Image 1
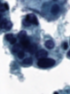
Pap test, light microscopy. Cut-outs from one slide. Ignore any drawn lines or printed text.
Finding: atypical glandular cells, favor neoplastic (AGC-FN)
Category: epithelial cell abnormality, glandular
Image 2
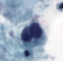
Finding: squamous metaplasia
Category: non-neoplastic finding
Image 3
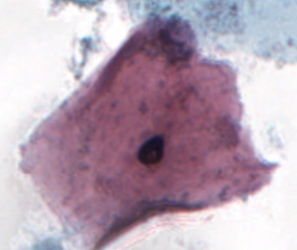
Finding: superficial squamous cell(s)
Category: normal cellular component
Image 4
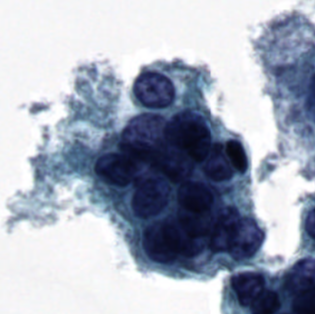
Finding: adenocarcinoma in situ (AIS)
Category: epithelial cell abnormality, glandular
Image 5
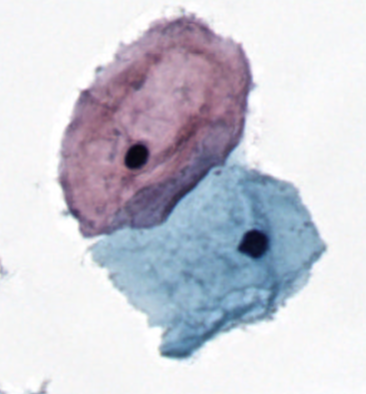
Finding: superficial squamous cell(s)
Category: normal cellular component
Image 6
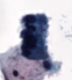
Finding: endocervical cell(s)
Category: normal cellular component